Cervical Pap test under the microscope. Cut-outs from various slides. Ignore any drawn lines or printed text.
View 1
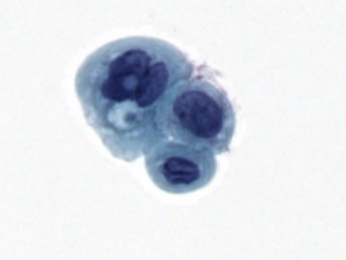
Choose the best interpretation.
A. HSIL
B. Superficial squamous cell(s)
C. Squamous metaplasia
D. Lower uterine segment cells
A. HSIL
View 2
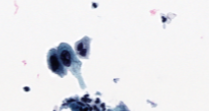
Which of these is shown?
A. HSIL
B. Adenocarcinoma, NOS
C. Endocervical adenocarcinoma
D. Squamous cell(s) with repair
A. HSIL